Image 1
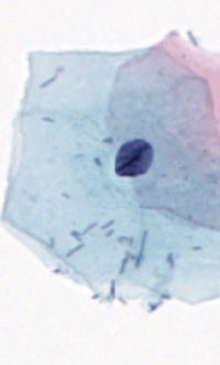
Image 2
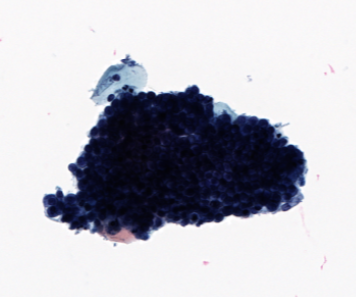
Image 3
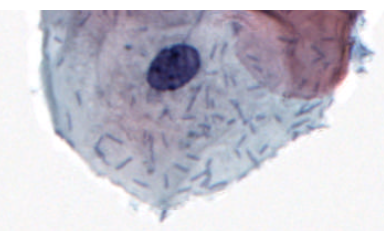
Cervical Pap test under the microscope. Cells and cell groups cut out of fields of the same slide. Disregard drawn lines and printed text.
Image 1: intermediate squamous cell(s)
Image 2: endocervical glandular cell(s)
Image 3: intermediate squamous cell(s)